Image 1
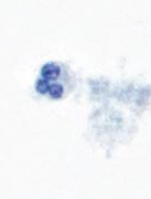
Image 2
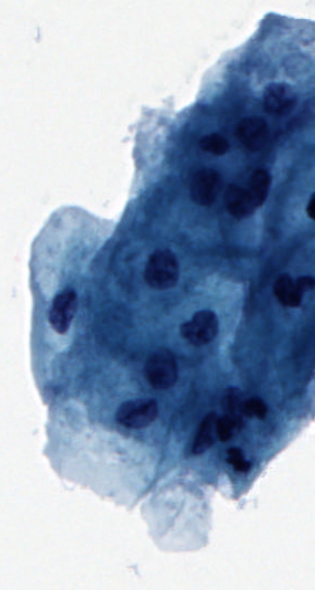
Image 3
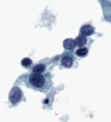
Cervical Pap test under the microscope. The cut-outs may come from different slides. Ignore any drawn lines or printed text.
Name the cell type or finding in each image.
Image 1: neutrophil(s)
Image 2: intermediate squamous cell(s)
Image 3: endometrial cells